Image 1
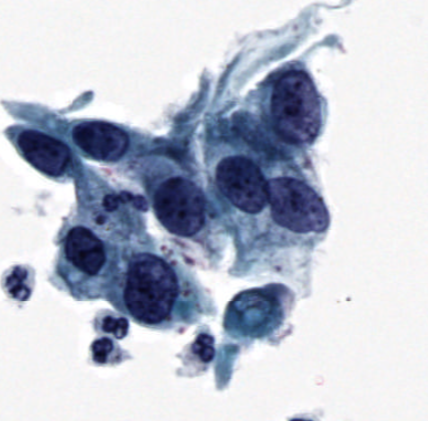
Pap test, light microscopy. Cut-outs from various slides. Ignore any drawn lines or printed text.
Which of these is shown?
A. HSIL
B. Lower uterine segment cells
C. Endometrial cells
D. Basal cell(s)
A. HSIL
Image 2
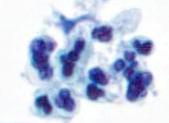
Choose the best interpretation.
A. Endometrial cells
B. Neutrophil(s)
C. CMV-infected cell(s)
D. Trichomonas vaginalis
B. Neutrophil(s)